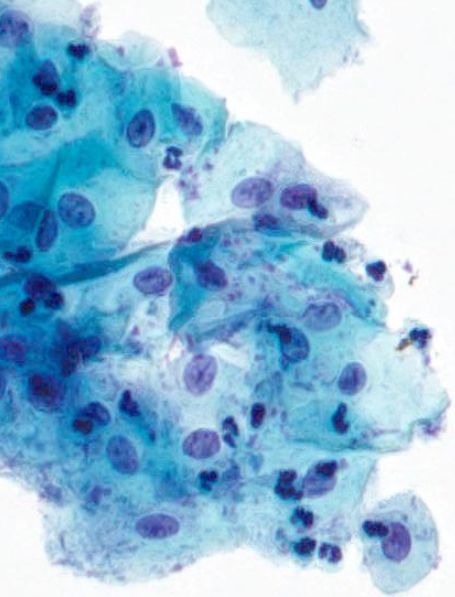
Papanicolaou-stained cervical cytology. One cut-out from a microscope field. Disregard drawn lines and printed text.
Finding: shift in flora suggestive of bacterial vaginosis
Category: organism